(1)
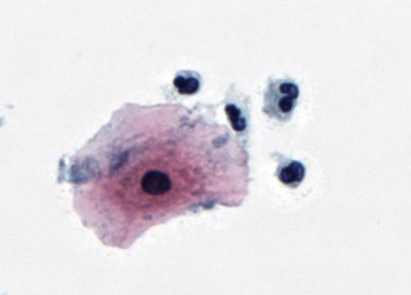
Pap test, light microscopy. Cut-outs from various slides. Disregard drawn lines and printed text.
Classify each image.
The finding here is superficial squamous cell(s).
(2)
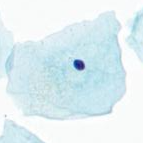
Interpretation: superficial squamous cell(s).
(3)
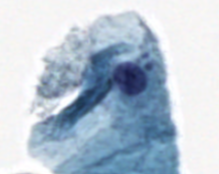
This shows intermediate squamous cell(s).
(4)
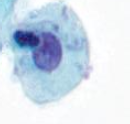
Read as squamous metaplasia.
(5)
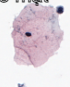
Superficial squamous cell(s). Category: normal cellular component.
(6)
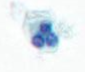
The finding here is neutrophil(s).
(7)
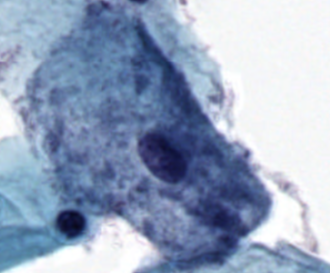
The finding here is Gardnerella vaginalis.
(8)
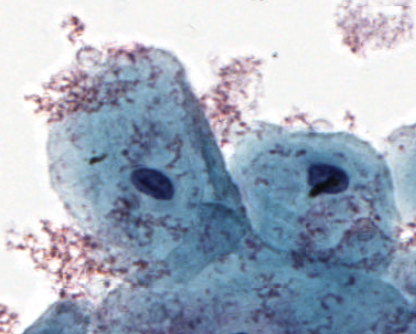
Seen here: intermediate squamous cell(s) (category: normal cellular component).